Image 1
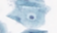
Cervical cytology, Papanicolaou stain.
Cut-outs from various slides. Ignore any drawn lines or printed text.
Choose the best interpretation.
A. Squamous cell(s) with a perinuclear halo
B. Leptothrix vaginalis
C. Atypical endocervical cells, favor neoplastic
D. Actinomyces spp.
A. Squamous cell(s) with a perinuclear halo
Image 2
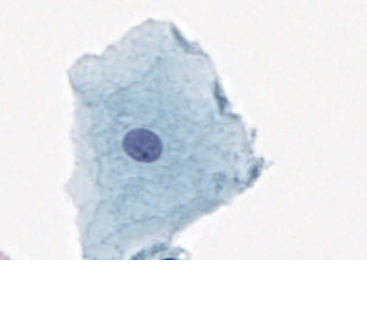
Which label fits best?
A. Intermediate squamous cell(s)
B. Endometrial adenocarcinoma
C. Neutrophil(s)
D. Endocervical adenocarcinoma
A. Intermediate squamous cell(s)
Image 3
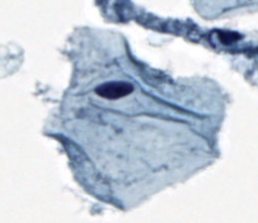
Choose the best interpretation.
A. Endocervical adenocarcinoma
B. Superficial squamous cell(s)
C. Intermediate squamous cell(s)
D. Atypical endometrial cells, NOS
B. Superficial squamous cell(s)